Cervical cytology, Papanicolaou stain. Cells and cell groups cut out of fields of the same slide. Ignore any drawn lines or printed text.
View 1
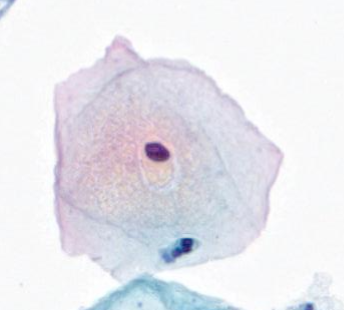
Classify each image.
Superficial squamous cell(s).
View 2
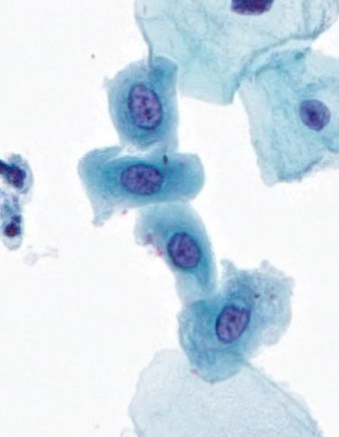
The finding here is squamous metaplasia.
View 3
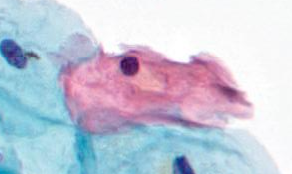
Interpretation: superficial squamous cell(s).
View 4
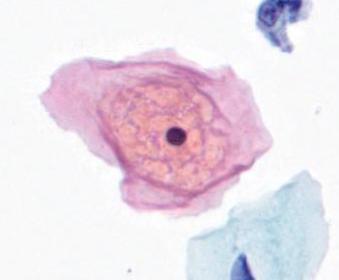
Interpretation: superficial squamous cell(s).
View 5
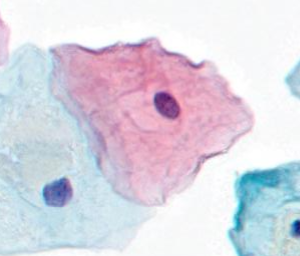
This shows superficial squamous cell(s).